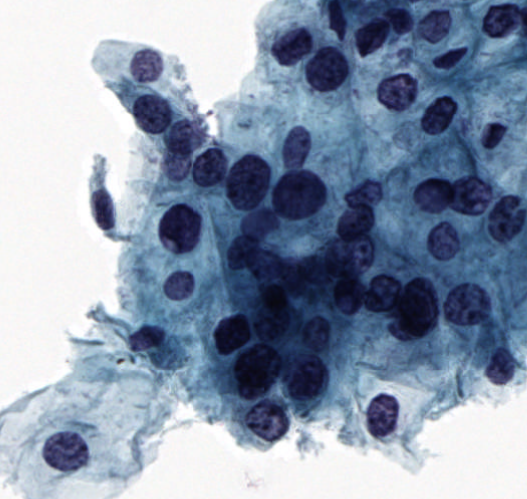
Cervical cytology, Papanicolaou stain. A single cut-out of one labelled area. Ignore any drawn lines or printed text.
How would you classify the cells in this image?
The finding here is low-grade squamous intraepithelial lesion (LSIL).